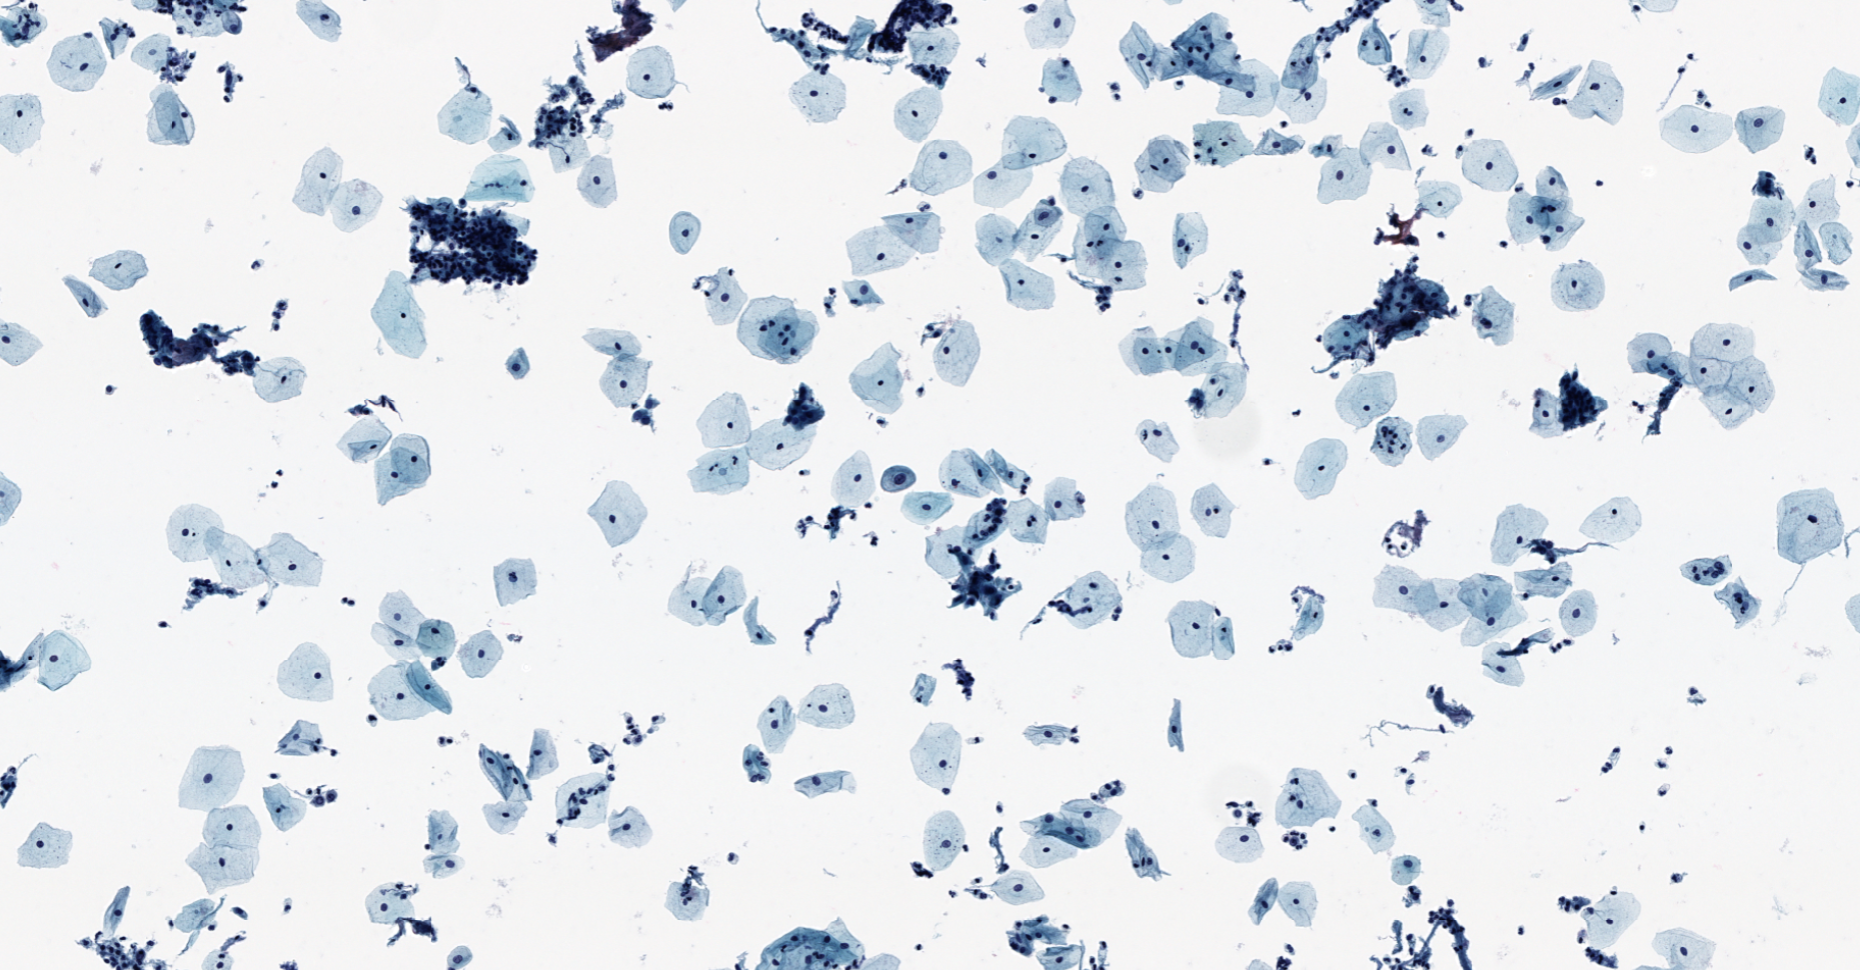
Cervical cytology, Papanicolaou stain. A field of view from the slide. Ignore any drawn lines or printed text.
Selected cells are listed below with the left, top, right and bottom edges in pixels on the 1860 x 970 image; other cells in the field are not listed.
1. Polymorphonuclear neutrophil(s): left=254, top=296, right=301, bottom=334
2. Polymorphonuclear neutrophil(s): left=259, top=460, right=308, bottom=500
3. Polymorphonuclear neutrophil(s): left=609, top=702, right=684, bottom=763
4. Polymorphonuclear neutrophil(s): left=1280, top=825, right=1319, bottom=862
5. Polymorphonuclear neutrophil(s): left=1582, top=679, right=1744, bottom=807